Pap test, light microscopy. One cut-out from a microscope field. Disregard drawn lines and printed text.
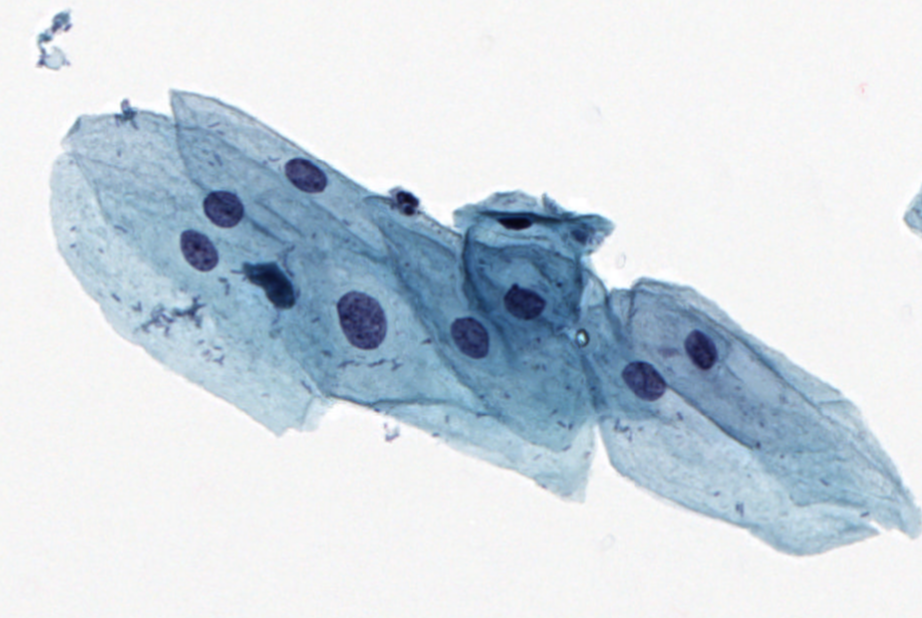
Interpretation: intermediate squamous cell(s).